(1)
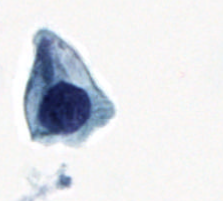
Cervical cytology, Papanicolaou stain.
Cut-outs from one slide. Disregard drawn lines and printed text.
Low-grade squamous intraepithelial lesion (LSIL). Category: epithelial cell abnormality, squamous.
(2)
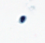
Polymorphonuclear neutrophil(s).
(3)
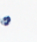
The finding here is polymorphonuclear neutrophil(s).
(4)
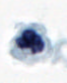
The finding here is polymorphonuclear neutrophil(s).
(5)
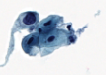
Low-grade squamous intraepithelial lesion (LSIL).